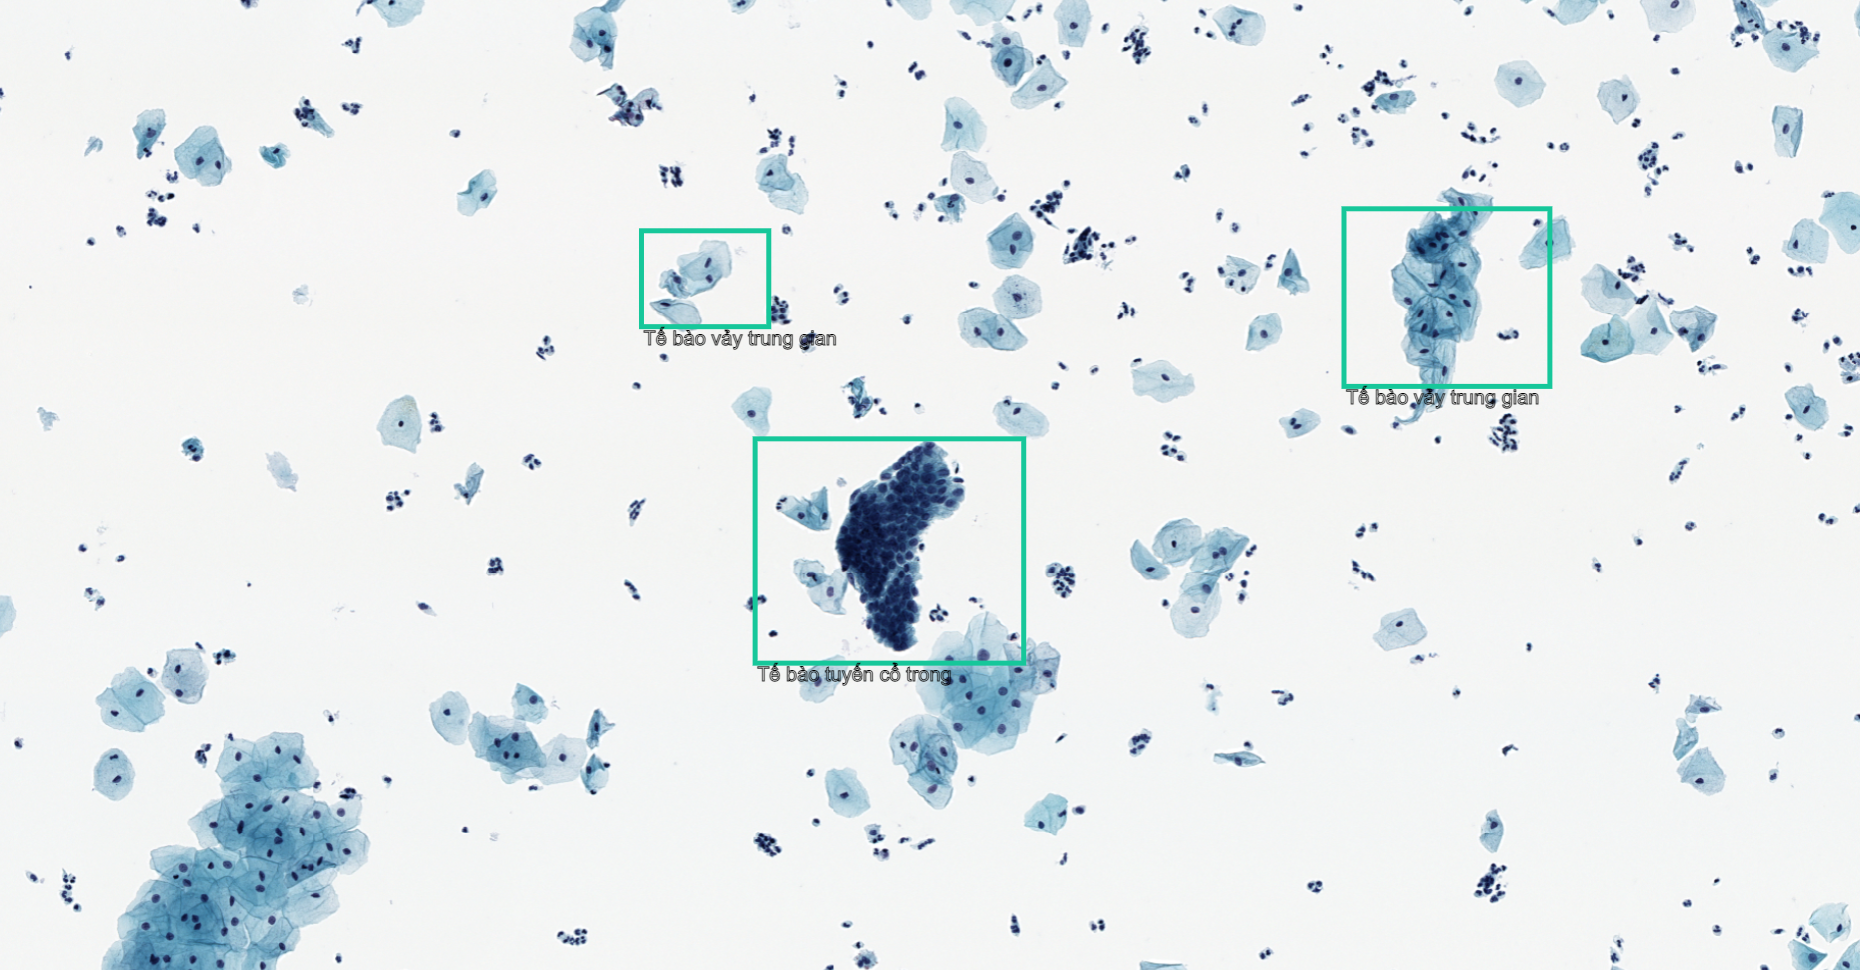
Gynecologic cytology (Pap test).
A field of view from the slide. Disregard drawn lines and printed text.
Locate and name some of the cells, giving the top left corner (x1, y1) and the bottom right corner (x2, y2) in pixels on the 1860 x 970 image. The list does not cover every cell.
Intermediate squamous cell(s) at x1=145, y1=107, x2=274, y2=228
Superficial squamous cell(s) at x1=341, y1=369, x2=478, y2=468
Intermediate squamous cell(s) at x1=641, y1=231, x2=769, y2=327
Endocervical cell(s) at x1=755, y1=439, x2=1024, y2=663
Intermediate squamous cell(s) at x1=898, y1=127, x2=1033, y2=228
Intermediate squamous cell(s) at x1=1344, y1=209, x2=1550, y2=386
Intermediate squamous cell(s) at x1=1350, y1=594, x2=1457, y2=680
Intermediate squamous cell(s) at x1=1474, y1=44, x2=1588, y2=122